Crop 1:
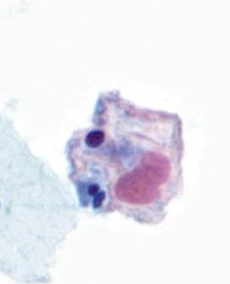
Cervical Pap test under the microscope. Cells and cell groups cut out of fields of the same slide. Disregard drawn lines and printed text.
The finding here is superficial squamous cell(s).
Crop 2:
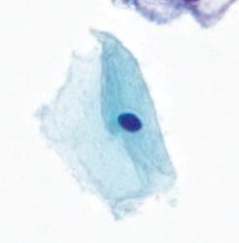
Interpretation: superficial squamous cell(s).
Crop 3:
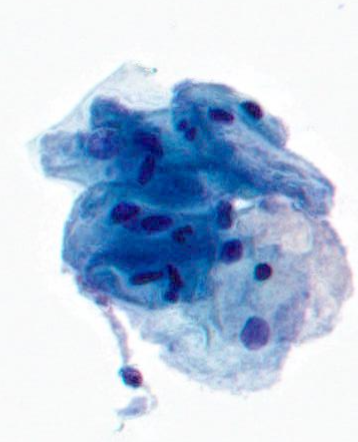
Interpretation: ASC-US.
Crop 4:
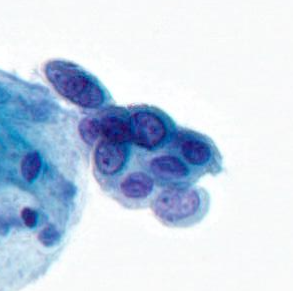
Atypical squamous cells, cannot exclude HSIL (ASC-H).
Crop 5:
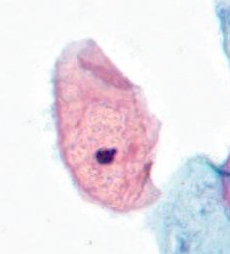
This shows superficial squamous cell(s).
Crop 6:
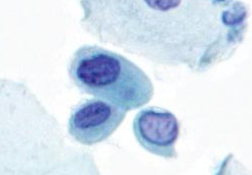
Atypical squamous cells, cannot exclude HSIL (ASC-H). Category: epithelial cell abnormality, squamous.
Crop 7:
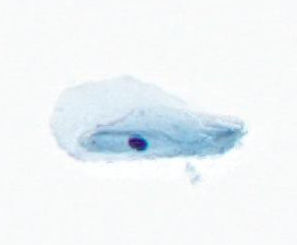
The finding here is superficial squamous cell(s).
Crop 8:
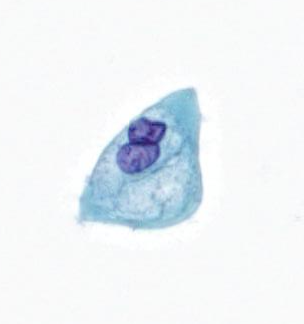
Interpretation: low-grade squamous intraepithelial lesion (LSIL).